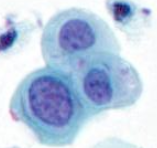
Cervical Pap test under the microscope.
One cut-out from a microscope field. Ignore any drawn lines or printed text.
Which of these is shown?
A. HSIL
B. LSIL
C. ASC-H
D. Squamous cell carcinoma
C. ASC-H